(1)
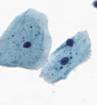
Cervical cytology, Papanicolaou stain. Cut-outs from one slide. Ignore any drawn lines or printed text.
Interpretation: superficial squamous cell(s).
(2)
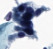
This shows endocervical glandular cell(s).
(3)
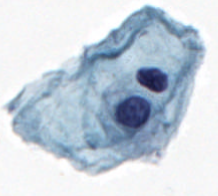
The finding here is intermediate squamous cell(s).
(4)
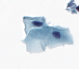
Seen here: intermediate squamous cell(s) (category: normal cellular component).
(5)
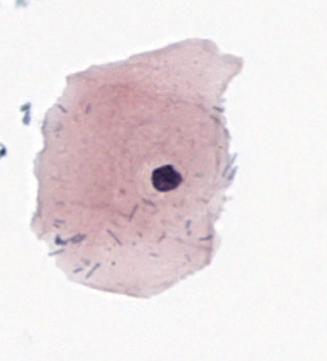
Superficial squamous cell(s). Category: normal cellular component.
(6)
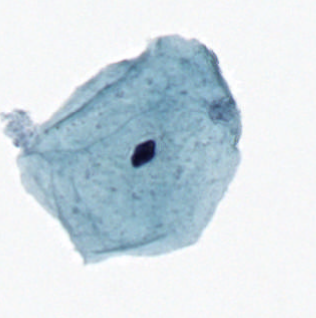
This shows superficial squamous cell(s).
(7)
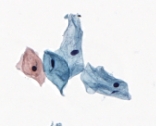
Seen here: superficial squamous cell(s) (category: normal cellular component).
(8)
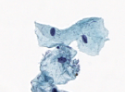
Superficial squamous cell(s).